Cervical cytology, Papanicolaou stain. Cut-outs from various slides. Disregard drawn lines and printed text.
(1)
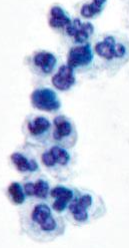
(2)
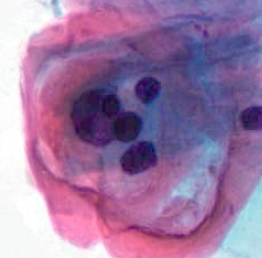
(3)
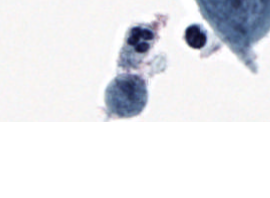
Image 1: neutrophil(s)
Image 2: low-grade squamous intraepithelial lesion (LSIL)
Image 3: Trichomonas vaginalis